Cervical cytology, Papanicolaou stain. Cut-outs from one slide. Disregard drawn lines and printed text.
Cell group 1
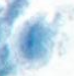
{"finding": "Trichomonas vaginalis", "category": "organism"}
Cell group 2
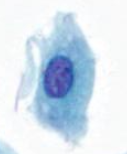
{"finding": "squamous metaplasia", "category": "non-neoplastic finding"}
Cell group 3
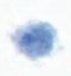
{"finding": "Trichomonas vaginalis", "category": "organism"}